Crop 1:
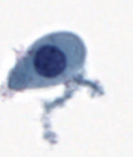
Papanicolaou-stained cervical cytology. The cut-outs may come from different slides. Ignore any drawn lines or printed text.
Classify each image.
This shows squamous metaplasia.
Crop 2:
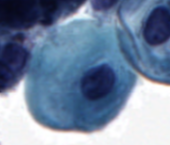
This shows squamous metaplasia.
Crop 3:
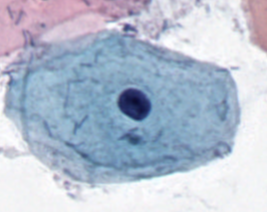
This shows intermediate squamous cell(s).
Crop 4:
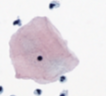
Seen here: superficial squamous cell(s) (category: normal cellular component).